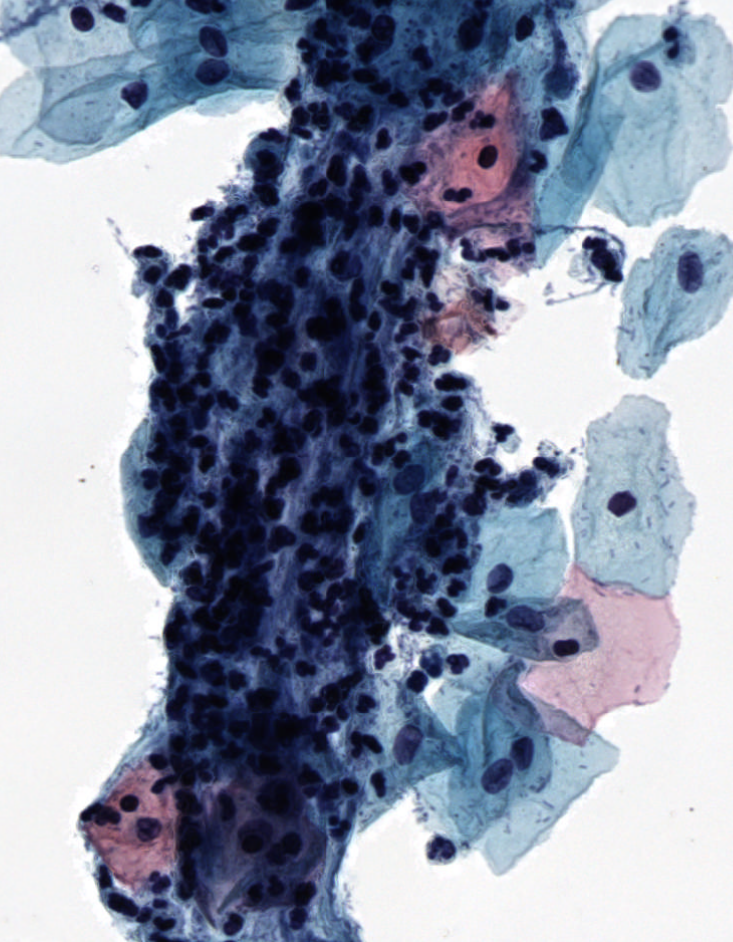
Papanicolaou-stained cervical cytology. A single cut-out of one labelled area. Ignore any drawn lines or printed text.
Finding: neutrophil(s)